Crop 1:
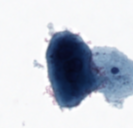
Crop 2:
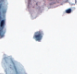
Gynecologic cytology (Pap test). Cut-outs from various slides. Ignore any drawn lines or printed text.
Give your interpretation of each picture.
Crop 1: cell(s) infected with herpes simplex virus (HSV)
Crop 2: Trichomonas vaginalis